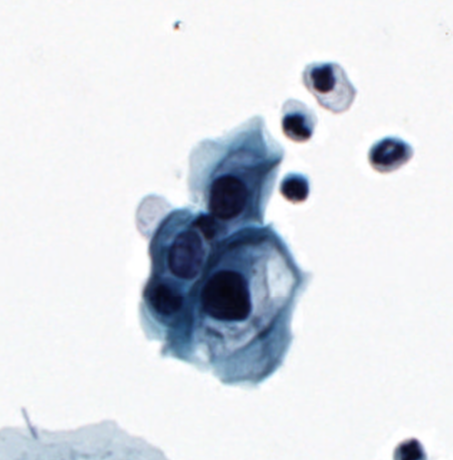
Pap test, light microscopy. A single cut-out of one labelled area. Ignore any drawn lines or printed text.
{"finding": "LSIL", "category": "epithelial cell abnormality, squamous"}